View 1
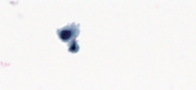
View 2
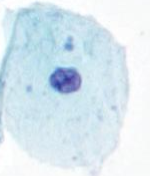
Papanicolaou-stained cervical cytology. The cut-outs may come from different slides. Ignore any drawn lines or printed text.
View 1: high-grade squamous intraepithelial lesion (HSIL)
View 2: intermediate squamous cell(s)